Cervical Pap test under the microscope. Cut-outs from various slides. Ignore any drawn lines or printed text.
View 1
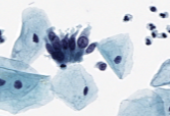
Interpretation: endocervical cell(s).
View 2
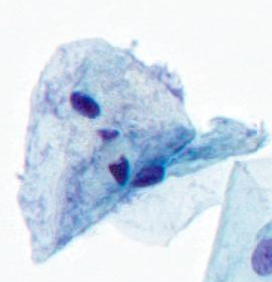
The finding here is LSIL.
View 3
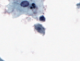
The finding here is Trichomonas vaginalis.
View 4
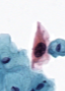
Read as LSIL.
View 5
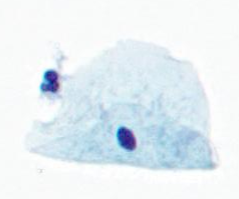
Seen here: intermediate squamous cell(s) (category: normal cellular component).
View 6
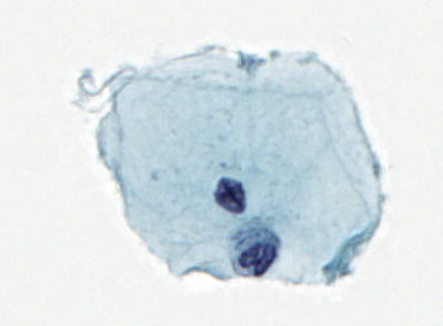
Interpretation: intermediate squamous cell(s).